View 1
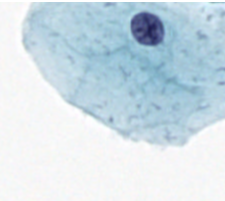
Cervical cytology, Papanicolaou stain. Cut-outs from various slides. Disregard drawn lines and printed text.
Interpretation: intermediate squamous cell(s).
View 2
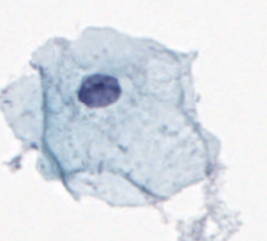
Read as intermediate squamous cell(s).
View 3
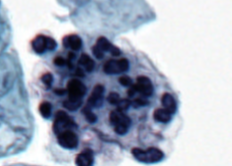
Polymorphonuclear neutrophil(s).
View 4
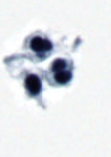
This shows polymorphonuclear neutrophil(s).